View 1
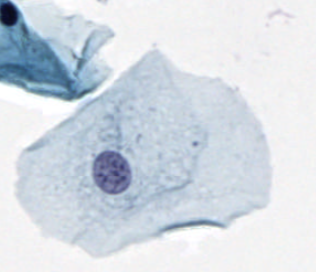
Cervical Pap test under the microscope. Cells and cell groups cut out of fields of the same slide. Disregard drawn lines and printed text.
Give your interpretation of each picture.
This shows intermediate squamous cell(s).
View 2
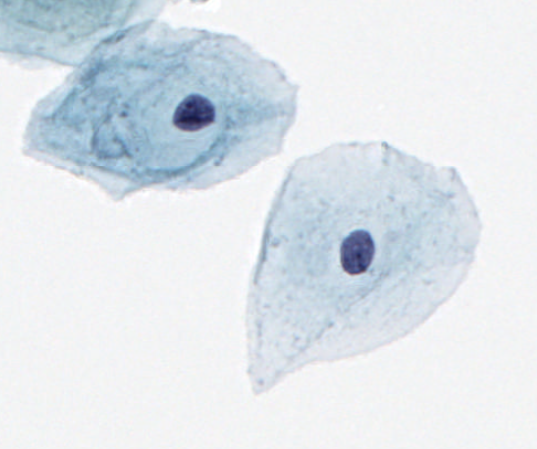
Seen here: intermediate squamous cell(s) (category: normal cellular component).